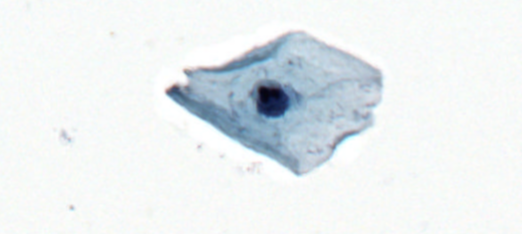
Papanicolaou-stained cervical cytology.
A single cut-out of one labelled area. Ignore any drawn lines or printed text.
The finding here is superficial squamous cell(s).